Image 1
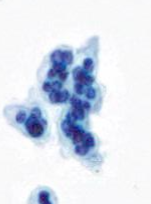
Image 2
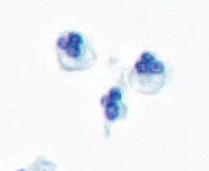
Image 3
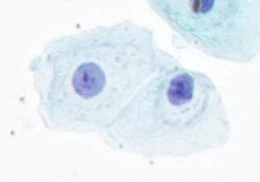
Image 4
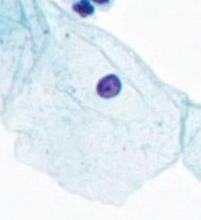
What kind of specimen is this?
Cervical cytology, Papanicolaou stain.
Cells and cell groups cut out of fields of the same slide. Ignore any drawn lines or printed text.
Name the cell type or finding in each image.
Image 1: neutrophil(s)
Image 2: neutrophil(s)
Image 3: intermediate squamous cell(s)
Image 4: superficial squamous cell(s)